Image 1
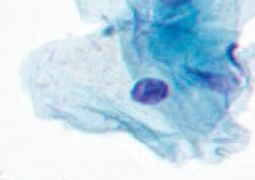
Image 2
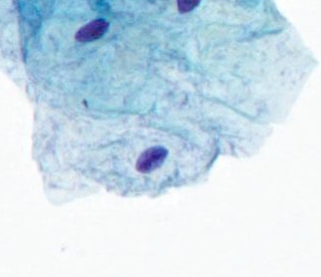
Papanicolaou-stained cervical cytology.
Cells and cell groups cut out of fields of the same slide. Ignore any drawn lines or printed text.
Image 1: atypical squamous cells of undetermined significance (ASC-US)
Image 2: atypical squamous cells of undetermined significance (ASC-US)